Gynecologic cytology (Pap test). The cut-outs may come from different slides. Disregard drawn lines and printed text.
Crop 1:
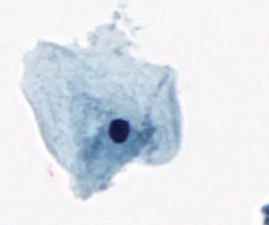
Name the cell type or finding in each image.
Interpretation: superficial squamous cell(s).
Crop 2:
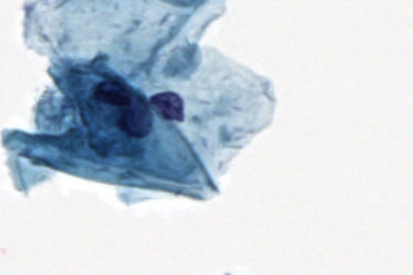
Seen here: intermediate squamous cell(s) (category: normal cellular component).
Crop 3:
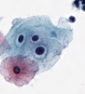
Squamous cell(s) with a perinuclear halo.
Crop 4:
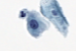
Read as squamous metaplasia.